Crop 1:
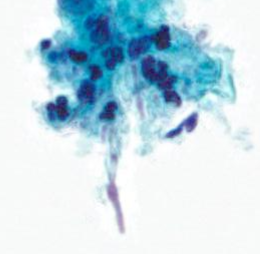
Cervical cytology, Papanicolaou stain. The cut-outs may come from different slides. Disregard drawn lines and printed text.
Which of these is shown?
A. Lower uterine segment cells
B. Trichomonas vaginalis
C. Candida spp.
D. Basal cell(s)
C. Candida spp.
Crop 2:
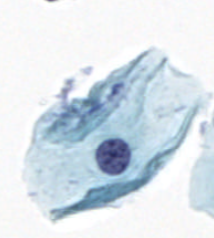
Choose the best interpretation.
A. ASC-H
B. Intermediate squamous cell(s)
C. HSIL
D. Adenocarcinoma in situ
B. Intermediate squamous cell(s)
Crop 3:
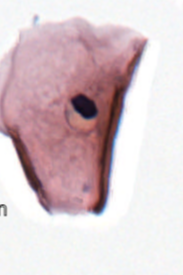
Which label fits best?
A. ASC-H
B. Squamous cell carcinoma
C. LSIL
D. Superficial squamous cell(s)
D. Superficial squamous cell(s)